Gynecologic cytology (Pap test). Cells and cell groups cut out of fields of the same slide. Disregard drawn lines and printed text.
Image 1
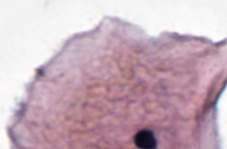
Seen here: superficial squamous cell(s) (category: normal cellular component).
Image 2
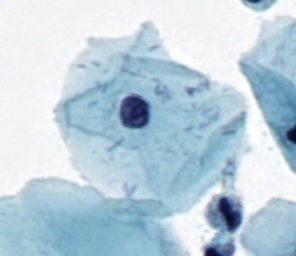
Read as intermediate squamous cell(s).
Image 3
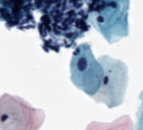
Intermediate squamous cell(s).
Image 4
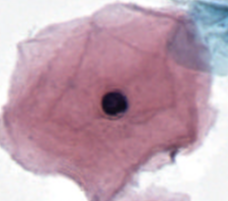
This shows superficial squamous cell(s).
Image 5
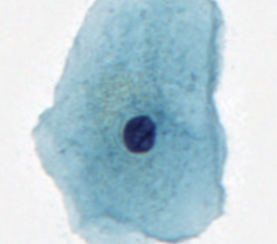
The finding here is intermediate squamous cell(s).
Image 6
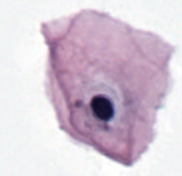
Interpretation: superficial squamous cell(s).